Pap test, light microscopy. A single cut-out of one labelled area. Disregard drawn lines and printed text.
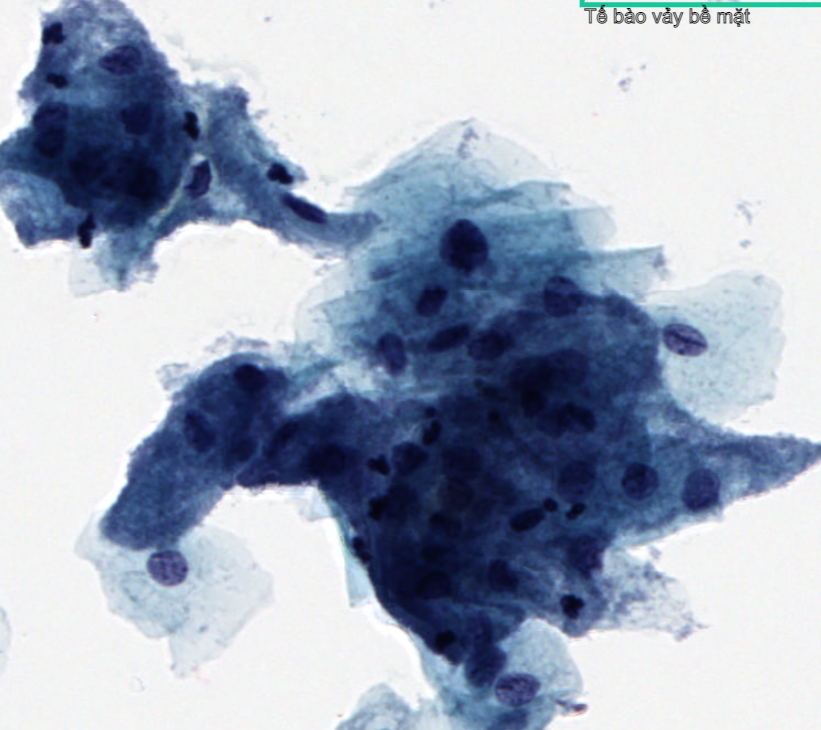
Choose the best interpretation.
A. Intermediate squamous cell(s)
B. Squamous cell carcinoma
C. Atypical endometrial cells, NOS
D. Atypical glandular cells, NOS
A. Intermediate squamous cell(s)